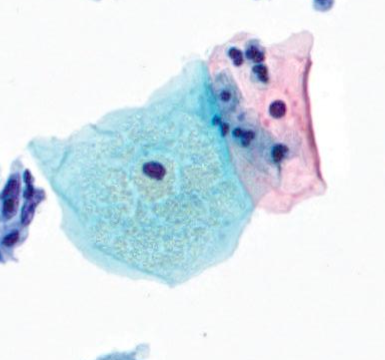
Gynecologic cytology (Pap test).
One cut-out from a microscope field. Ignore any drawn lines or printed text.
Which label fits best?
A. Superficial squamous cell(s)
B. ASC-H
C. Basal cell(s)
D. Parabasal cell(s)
A. Superficial squamous cell(s)